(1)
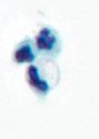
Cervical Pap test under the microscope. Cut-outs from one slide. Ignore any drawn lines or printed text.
Finding: polymorphonuclear neutrophil(s)
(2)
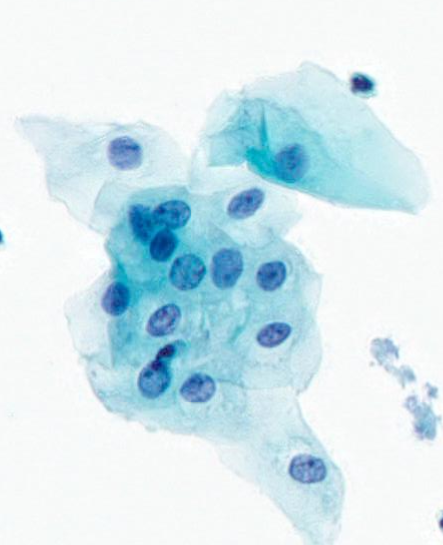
Finding: intermediate squamous cell(s)
Category: normal cellular component